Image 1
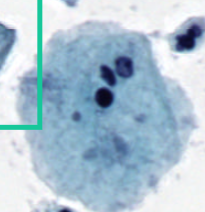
Cervical Pap test under the microscope.
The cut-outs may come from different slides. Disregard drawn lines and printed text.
Read as superficial squamous cell(s).
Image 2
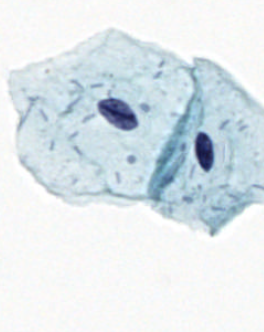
Interpretation: intermediate squamous cell(s).
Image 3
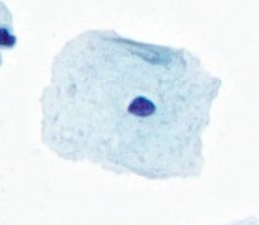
Intermediate squamous cell(s). Category: normal cellular component.
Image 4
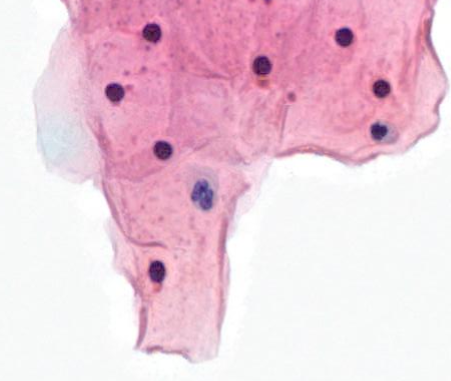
Interpretation: superficial squamous cell(s).